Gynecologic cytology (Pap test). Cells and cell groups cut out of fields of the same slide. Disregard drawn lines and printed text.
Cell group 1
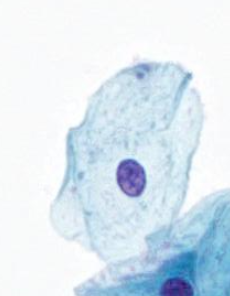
{"finding": "intermediate squamous cell(s)", "category": "normal cellular component"}
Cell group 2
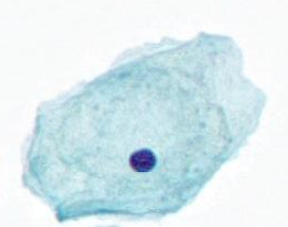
{"finding": "superficial squamous cell(s)", "category": "normal cellular component"}
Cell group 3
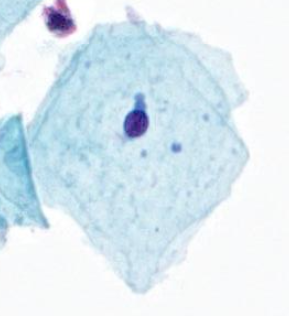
{"finding": "superficial squamous cell(s)", "category": "normal cellular component"}
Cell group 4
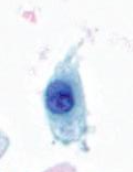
{"finding": "squamous metaplasia", "category": "non-neoplastic finding"}
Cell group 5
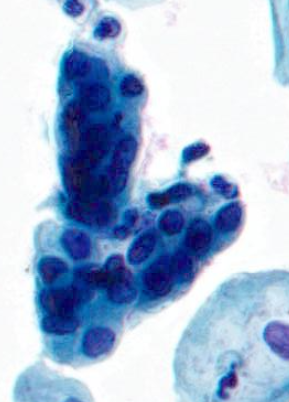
{"finding": "ASC-H", "category": "epithelial cell abnormality, squamous"}
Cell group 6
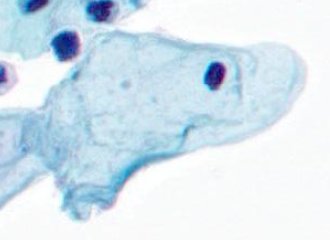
{"finding": "superficial squamous cell(s)", "category": "normal cellular component"}
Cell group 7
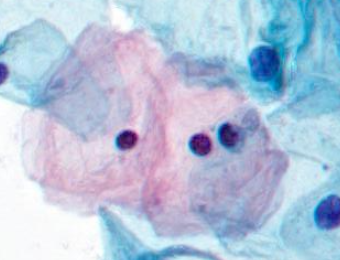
{"finding": "superficial squamous cell(s)", "category": "normal cellular component"}
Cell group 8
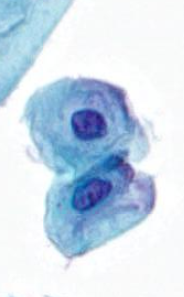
{"finding": "ASC-H", "category": "epithelial cell abnormality, squamous"}